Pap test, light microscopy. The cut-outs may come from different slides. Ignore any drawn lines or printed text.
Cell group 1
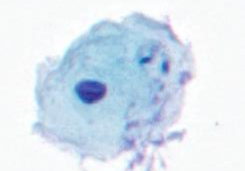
Seen here: intermediate squamous cell(s) (category: normal cellular component).
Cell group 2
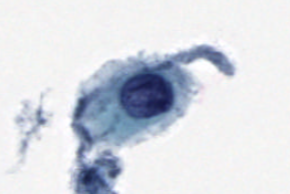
Read as atypical squamous cells of undetermined significance (ASC-US).
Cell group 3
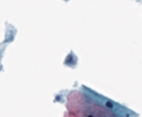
Trichomonas vaginalis. Category: organism.
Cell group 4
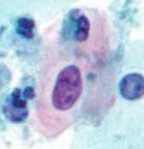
Interpretation: atypical squamous cells of undetermined significance (ASC-US).